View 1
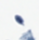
Papanicolaou-stained cervical cytology.
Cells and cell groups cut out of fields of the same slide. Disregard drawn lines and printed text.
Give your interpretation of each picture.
Seen here: Trichomonas vaginalis (category: organism).
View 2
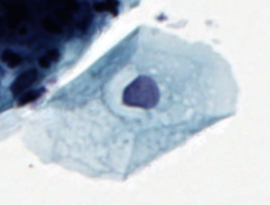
Seen here: squamous cell(s) with repair (category: non-neoplastic finding).
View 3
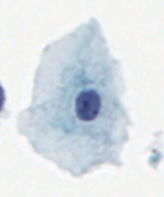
Read as intermediate squamous cell(s).